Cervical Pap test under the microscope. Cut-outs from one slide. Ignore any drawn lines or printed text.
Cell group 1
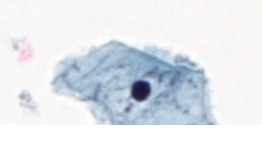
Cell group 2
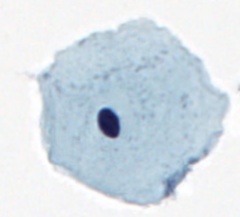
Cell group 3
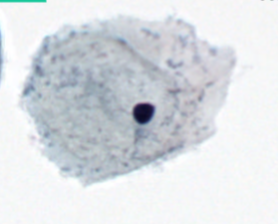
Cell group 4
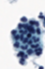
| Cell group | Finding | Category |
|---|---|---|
| 1 | superficial squamous cell(s) | normal cellular component |
| 2 | superficial squamous cell(s) | normal cellular component |
| 3 | superficial squamous cell(s) | normal cellular component |
| 4 | neutrophil(s) | - |